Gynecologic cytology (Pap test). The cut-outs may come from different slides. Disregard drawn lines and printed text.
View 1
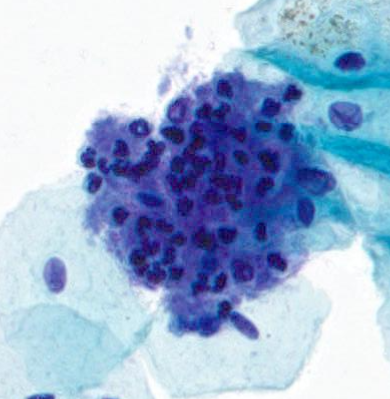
{"finding": "neutrophil(s)"}
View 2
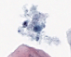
{"finding": "Trichomonas vaginalis", "category": "organism"}
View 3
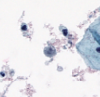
{"finding": "Trichomonas vaginalis", "category": "organism"}